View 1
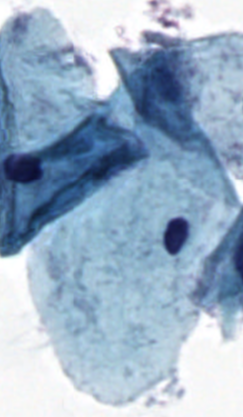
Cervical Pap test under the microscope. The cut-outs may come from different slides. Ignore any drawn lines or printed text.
The finding here is superficial squamous cell(s).
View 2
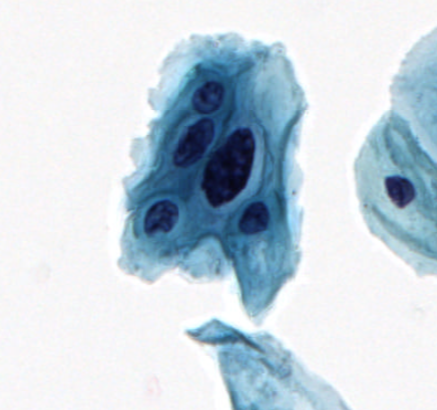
Read as ASC-H.
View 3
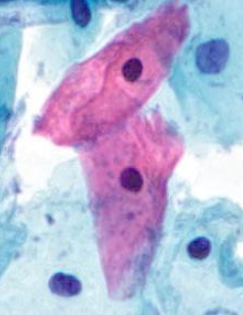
Seen here: superficial squamous cell(s) (category: normal cellular component).
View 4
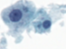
Interpretation: Gardnerella vaginalis.
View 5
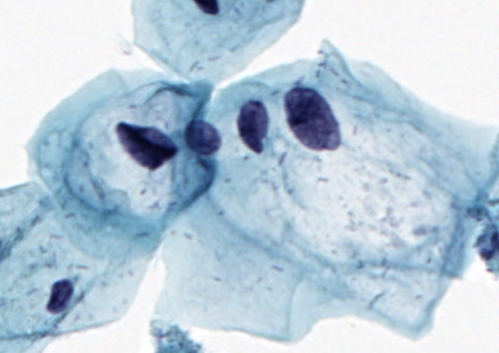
The finding here is atypical squamous cells of undetermined significance (ASC-US).